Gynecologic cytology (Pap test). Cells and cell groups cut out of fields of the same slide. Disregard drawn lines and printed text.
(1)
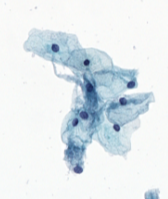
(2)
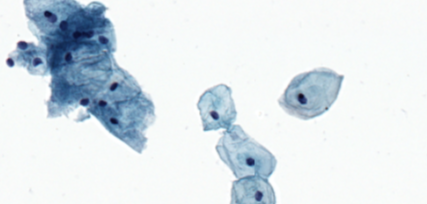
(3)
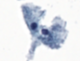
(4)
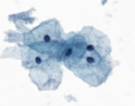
Image 1: intermediate squamous cell(s)
Image 2: superficial squamous cell(s)
Image 3: Gardnerella vaginalis (shift in flora suggestive of bacterial vaginosis)
Image 4: intermediate squamous cell(s)